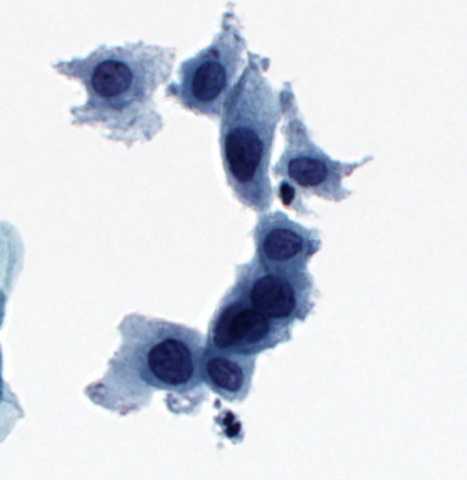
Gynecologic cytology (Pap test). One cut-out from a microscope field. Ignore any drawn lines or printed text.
Squamous metaplasia.